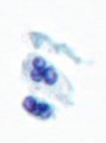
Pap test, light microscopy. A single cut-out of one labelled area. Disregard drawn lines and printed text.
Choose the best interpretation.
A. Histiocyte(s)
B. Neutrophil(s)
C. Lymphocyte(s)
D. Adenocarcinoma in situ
B. Neutrophil(s)